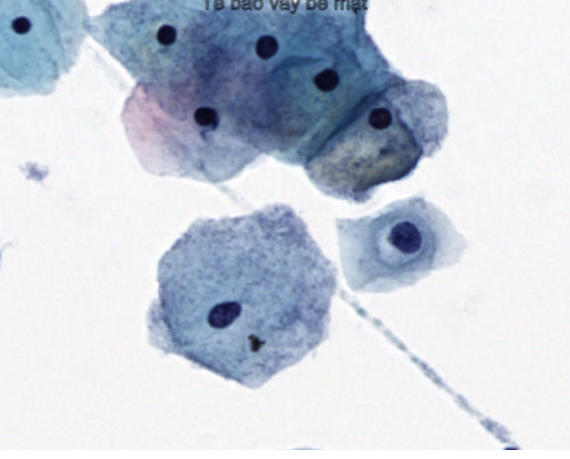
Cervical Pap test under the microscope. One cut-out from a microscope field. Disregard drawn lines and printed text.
The finding here is Candida spp.